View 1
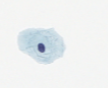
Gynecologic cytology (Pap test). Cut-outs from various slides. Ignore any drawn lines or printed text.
Intermediate squamous cell(s). Category: normal cellular component.
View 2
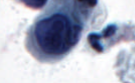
The finding here is atypical glandular cells, favor neoplastic.
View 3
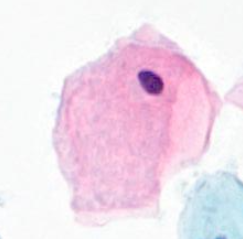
This shows superficial squamous cell(s).
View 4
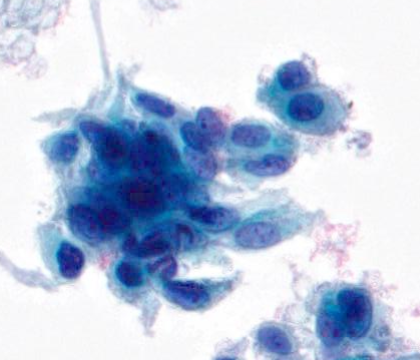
The finding here is high-grade squamous intraepithelial lesion (HSIL).
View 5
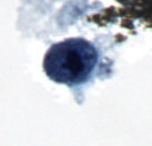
Interpretation: parabasal cell(s).